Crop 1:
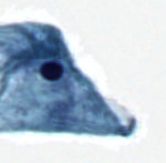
Cervical cytology, Papanicolaou stain.
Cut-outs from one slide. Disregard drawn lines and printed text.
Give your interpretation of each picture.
Seen here: superficial squamous cell(s) (category: normal cellular component).
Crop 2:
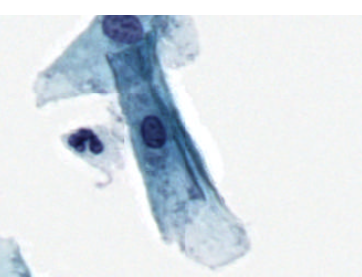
Read as intermediate squamous cell(s).
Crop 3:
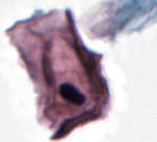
This shows superficial squamous cell(s).
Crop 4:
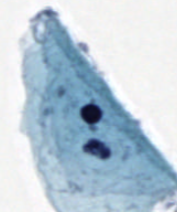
Seen here: superficial squamous cell(s) (category: normal cellular component).
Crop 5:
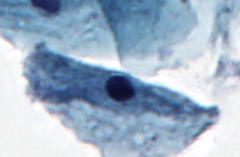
The finding here is intermediate squamous cell(s).
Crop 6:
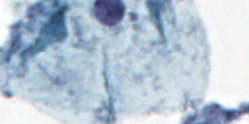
Intermediate squamous cell(s). Category: normal cellular component.
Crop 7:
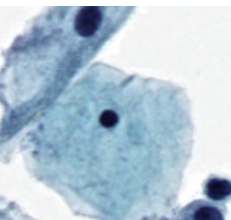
The finding here is superficial squamous cell(s).
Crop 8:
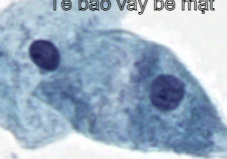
Intermediate squamous cell(s). Category: normal cellular component.